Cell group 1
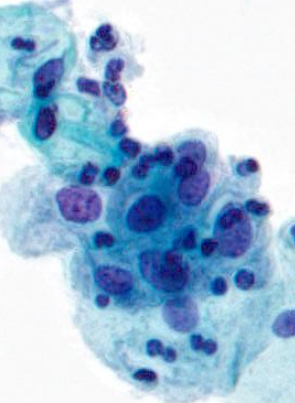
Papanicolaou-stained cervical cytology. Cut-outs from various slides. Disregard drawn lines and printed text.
This shows atypical squamous cells, cannot exclude HSIL (ASC-H).
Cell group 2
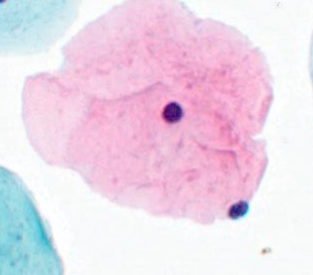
Interpretation: superficial squamous cell(s).
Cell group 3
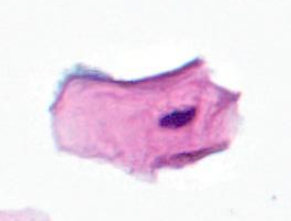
This shows superficial squamous cell(s).
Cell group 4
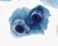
The finding here is low-grade squamous intraepithelial lesion (LSIL).
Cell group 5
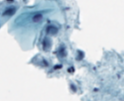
Trichomonas vaginalis.